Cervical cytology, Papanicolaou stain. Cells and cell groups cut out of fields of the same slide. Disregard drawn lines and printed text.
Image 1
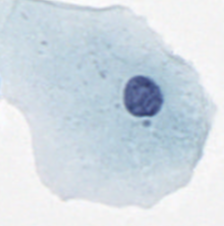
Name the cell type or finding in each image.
Intermediate squamous cell(s).
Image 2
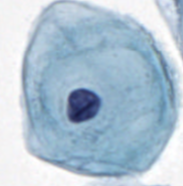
Superficial squamous cell(s).
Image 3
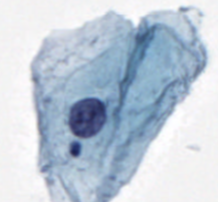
Intermediate squamous cell(s).
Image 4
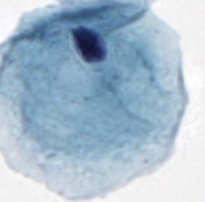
Read as intermediate squamous cell(s).
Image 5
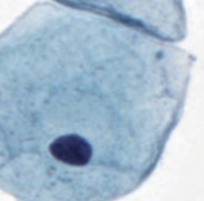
Read as intermediate squamous cell(s).
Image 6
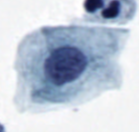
Intermediate squamous cell(s).